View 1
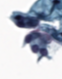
Pap test, light microscopy.
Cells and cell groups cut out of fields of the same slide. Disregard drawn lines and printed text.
Finding: endocervical cell(s)
Category: normal cellular component
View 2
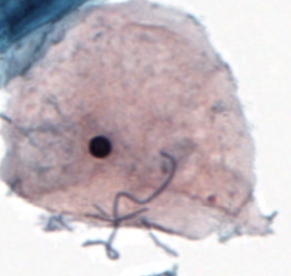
Finding: superficial squamous cell(s)
Category: normal cellular component
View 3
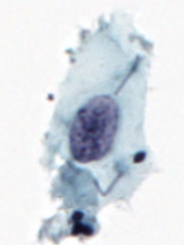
Finding: parabasal cell(s)
Category: normal cellular component
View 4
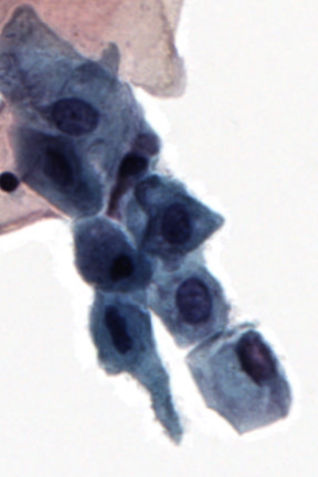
Finding: parabasal cell(s)
Category: normal cellular component